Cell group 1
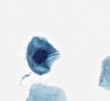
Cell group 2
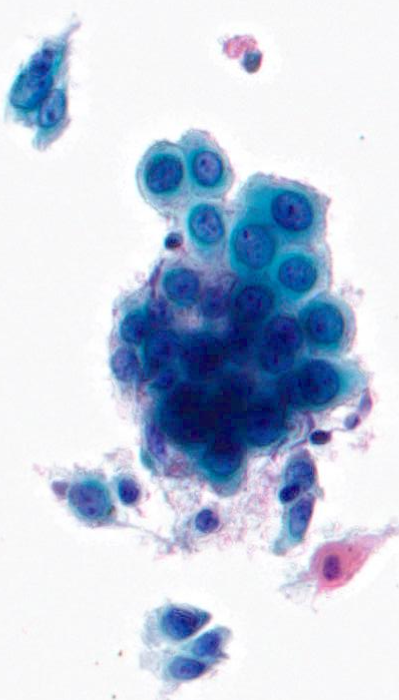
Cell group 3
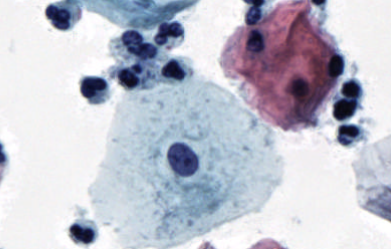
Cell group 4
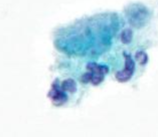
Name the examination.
Cervical cytology, Papanicolaou stain.
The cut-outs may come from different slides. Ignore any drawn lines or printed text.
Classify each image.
Cell group 1: ASC-US
Cell group 2: HSIL
Cell group 3: intermediate squamous cell(s)
Cell group 4: neutrophil(s)